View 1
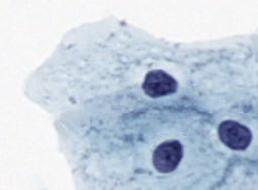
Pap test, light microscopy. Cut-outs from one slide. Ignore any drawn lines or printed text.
Squamous cell(s) with a perinuclear halo.
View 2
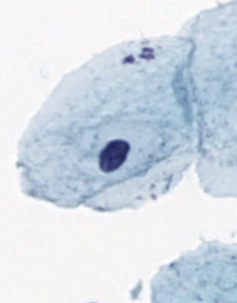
Intermediate squamous cell(s).